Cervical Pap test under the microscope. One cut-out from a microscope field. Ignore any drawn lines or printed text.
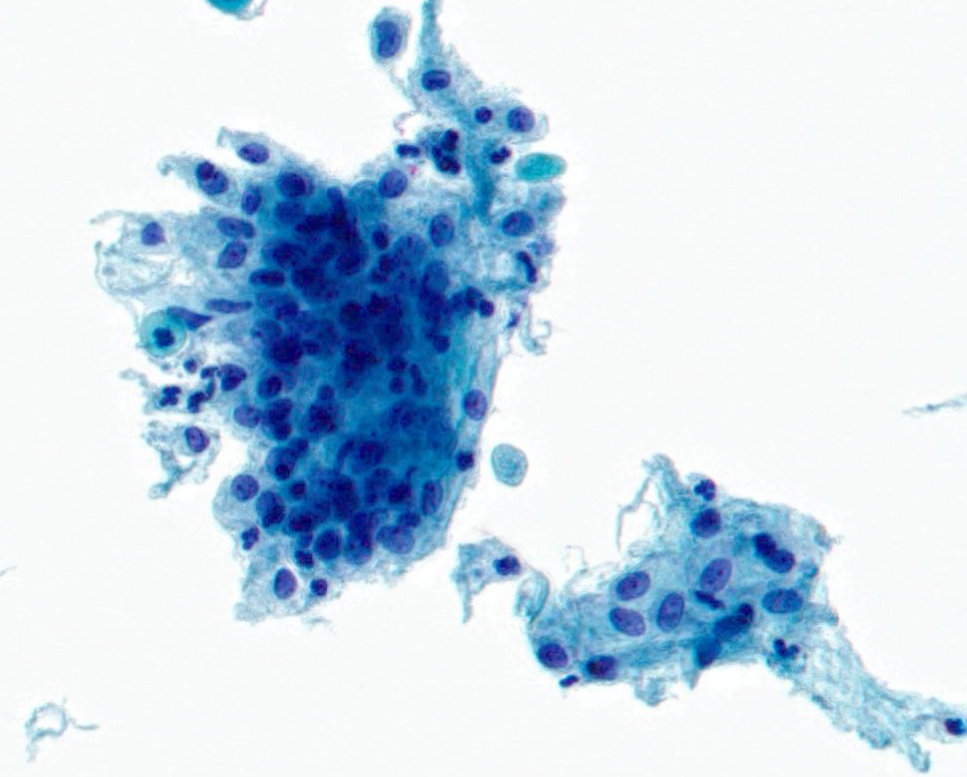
Interpretation: squamous metaplasia.